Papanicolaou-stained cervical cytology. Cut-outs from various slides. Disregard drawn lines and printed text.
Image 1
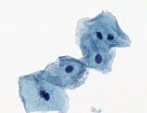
The finding here is intermediate squamous cell(s).
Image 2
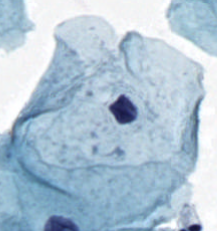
Interpretation: intermediate squamous cell(s).
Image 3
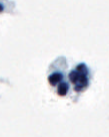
The finding here is polymorphonuclear neutrophil(s).
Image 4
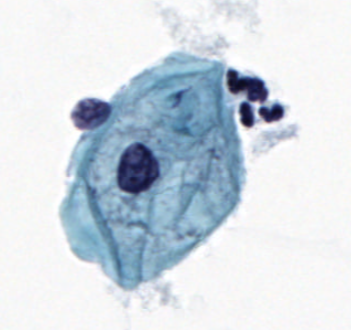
Seen here: ASC-US (category: epithelial cell abnormality, squamous).
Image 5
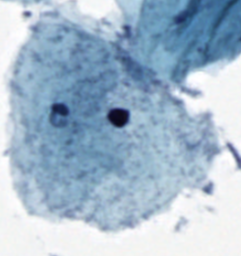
Superficial squamous cell(s). Category: normal cellular component.
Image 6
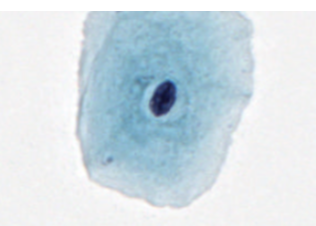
Read as superficial squamous cell(s).
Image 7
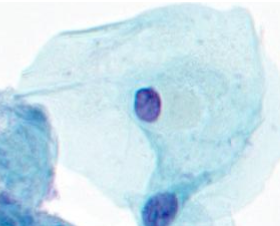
Read as ASC-US.
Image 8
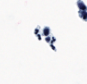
This shows polymorphonuclear neutrophil(s).